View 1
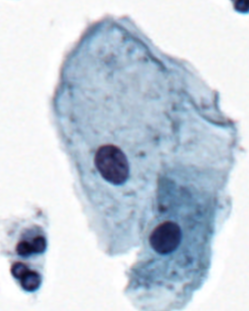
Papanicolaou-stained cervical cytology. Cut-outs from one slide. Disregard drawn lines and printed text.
Interpretation: intermediate squamous cell(s).
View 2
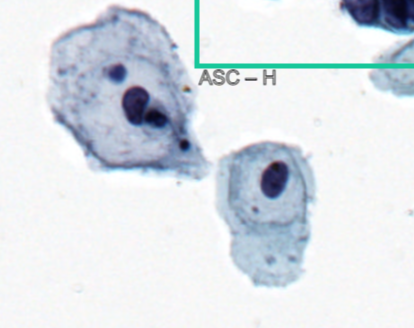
The finding here is squamous cell(s) with a perinuclear halo.
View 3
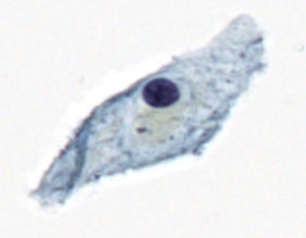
The finding here is intermediate squamous cell(s).
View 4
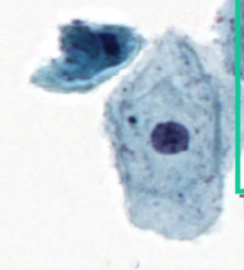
Seen here: intermediate squamous cell(s) (category: normal cellular component).
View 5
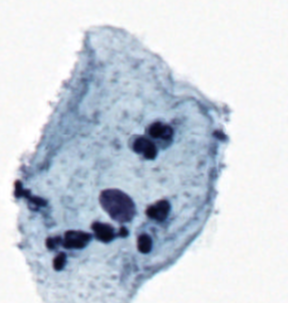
The finding here is intermediate squamous cell(s).